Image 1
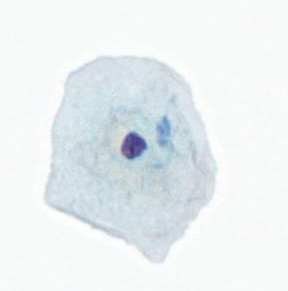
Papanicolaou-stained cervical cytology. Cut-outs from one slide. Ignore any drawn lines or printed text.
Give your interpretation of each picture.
This shows superficial squamous cell(s).
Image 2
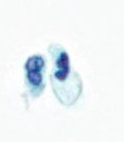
Read as polymorphonuclear neutrophil(s).
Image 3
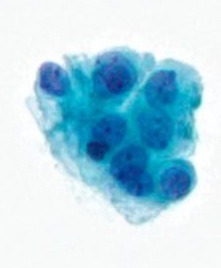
This shows squamous metaplasia.
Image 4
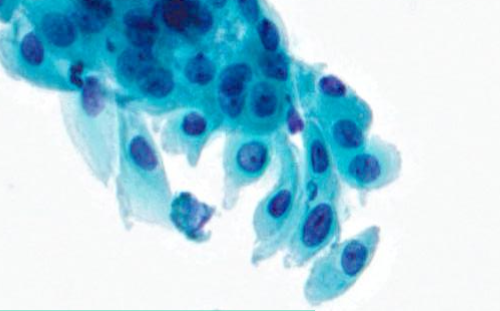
Interpretation: squamous metaplasia.